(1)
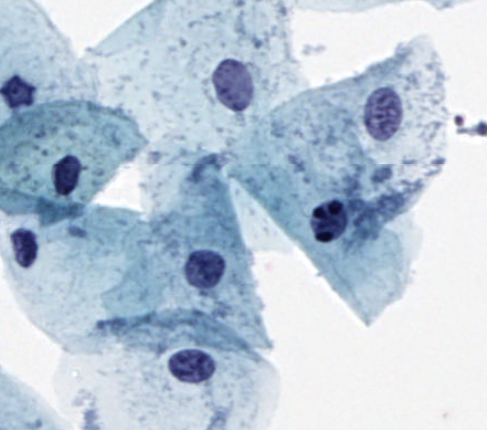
Pap test, light microscopy.
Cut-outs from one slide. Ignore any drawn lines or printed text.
{"finding": "intermediate squamous cell(s)", "category": "normal cellular component"}
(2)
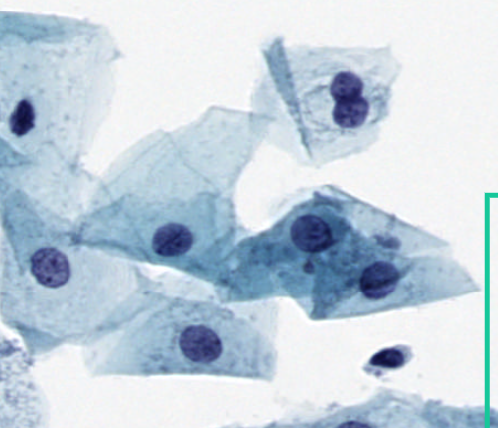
{"finding": "intermediate squamous cell(s)", "category": "normal cellular component"}